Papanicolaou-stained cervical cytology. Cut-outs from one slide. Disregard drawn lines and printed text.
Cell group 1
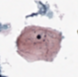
{"finding": "superficial squamous cell(s)", "category": "normal cellular component"}
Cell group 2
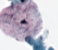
{"finding": "superficial squamous cell(s)", "category": "normal cellular component"}
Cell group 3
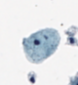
{"finding": "superficial squamous cell(s)", "category": "normal cellular component"}
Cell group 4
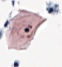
{"finding": "superficial squamous cell(s)", "category": "normal cellular component"}
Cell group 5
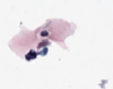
{"finding": "superficial squamous cell(s)", "category": "normal cellular component"}
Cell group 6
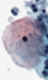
{"finding": "superficial squamous cell(s)", "category": "normal cellular component"}